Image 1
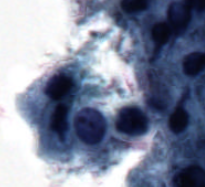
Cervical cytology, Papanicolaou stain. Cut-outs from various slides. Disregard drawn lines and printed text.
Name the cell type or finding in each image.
Seen here: squamous metaplasia (category: non-neoplastic finding).
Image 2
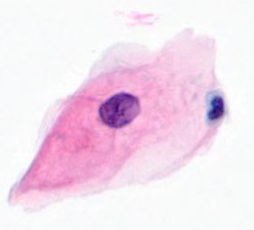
Interpretation: atypical squamous cells of undetermined significance (ASC-US).
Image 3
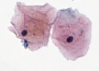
The finding here is superficial squamous cell(s).
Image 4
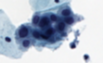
This shows squamous metaplasia.